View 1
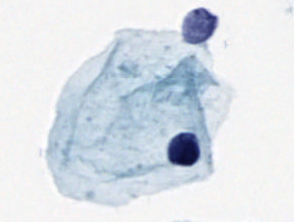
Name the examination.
Pap test, light microscopy.
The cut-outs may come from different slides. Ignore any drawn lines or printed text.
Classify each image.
Seen here: intermediate squamous cell(s) (category: normal cellular component).
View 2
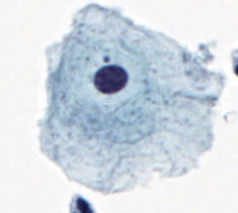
Seen here: intermediate squamous cell(s) (category: normal cellular component).
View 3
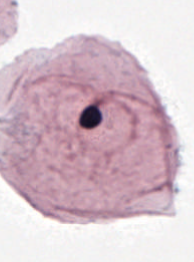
Superficial squamous cell(s). Category: normal cellular component.
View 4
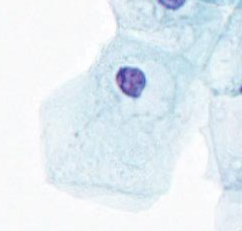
Intermediate squamous cell(s).
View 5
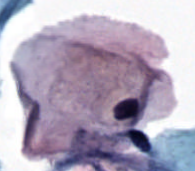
This shows superficial squamous cell(s).